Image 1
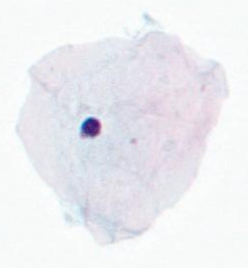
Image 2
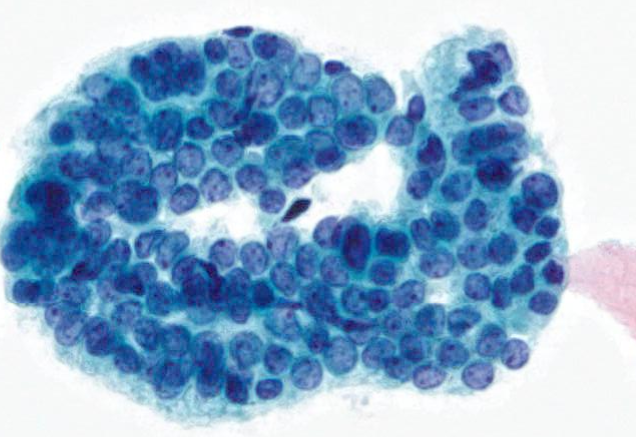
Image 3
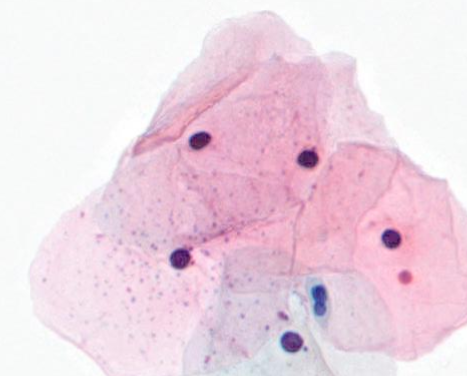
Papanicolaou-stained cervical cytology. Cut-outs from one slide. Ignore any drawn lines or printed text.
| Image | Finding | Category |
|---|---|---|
| 1 | superficial squamous cell(s) | normal cellular component |
| 2 | endocervical cell(s) | normal cellular component |
| 3 | superficial squamous cell(s) | normal cellular component |